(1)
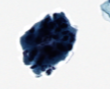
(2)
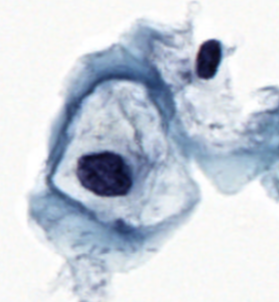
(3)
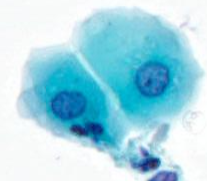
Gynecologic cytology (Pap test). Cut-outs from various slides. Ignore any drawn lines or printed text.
Image 1: squamous cell(s) with repair
Image 2: LSIL
Image 3: squamous metaplasia